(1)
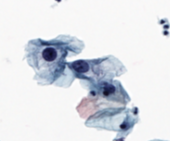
Cervical Pap test under the microscope.
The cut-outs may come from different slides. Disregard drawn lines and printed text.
Seen here: low-grade squamous intraepithelial lesion (LSIL) (category: epithelial cell abnormality, squamous).
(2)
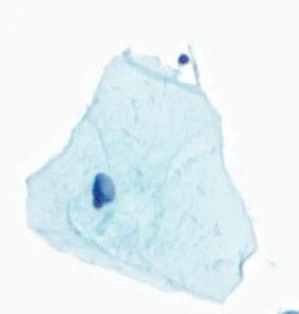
The finding here is intermediate squamous cell(s).
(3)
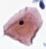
Read as superficial squamous cell(s).
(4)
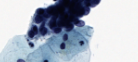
This shows HSIL.
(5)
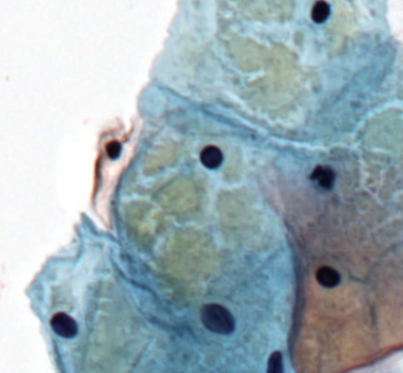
The finding here is superficial squamous cell(s).